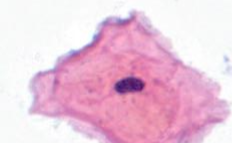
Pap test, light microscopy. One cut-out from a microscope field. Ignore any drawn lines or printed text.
{"finding": "superficial squamous cell(s)", "category": "normal cellular component"}